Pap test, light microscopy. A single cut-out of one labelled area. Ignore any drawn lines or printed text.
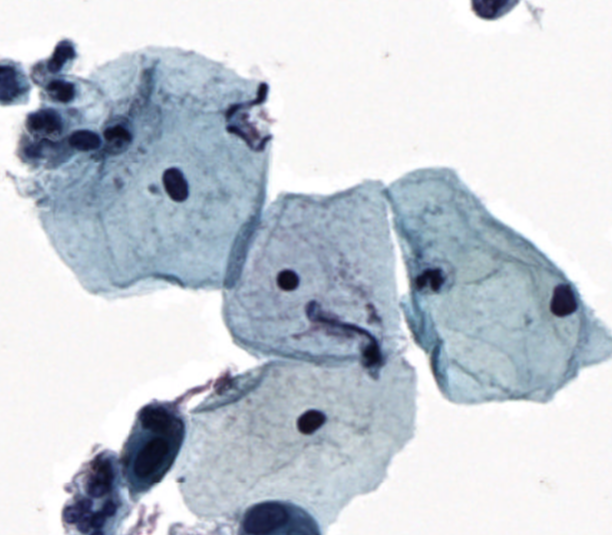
{"finding": "superficial squamous cell(s)", "category": "normal cellular component"}